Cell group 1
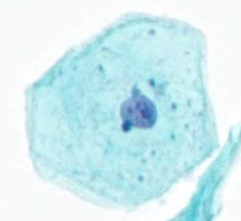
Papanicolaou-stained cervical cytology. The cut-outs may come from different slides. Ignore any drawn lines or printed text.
Finding: intermediate squamous cell(s)
Category: normal cellular component
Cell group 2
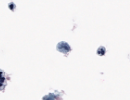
Finding: Trichomonas vaginalis
Category: organism